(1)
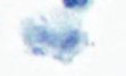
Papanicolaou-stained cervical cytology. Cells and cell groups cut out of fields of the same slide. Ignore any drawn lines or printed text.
This shows Trichomonas vaginalis.
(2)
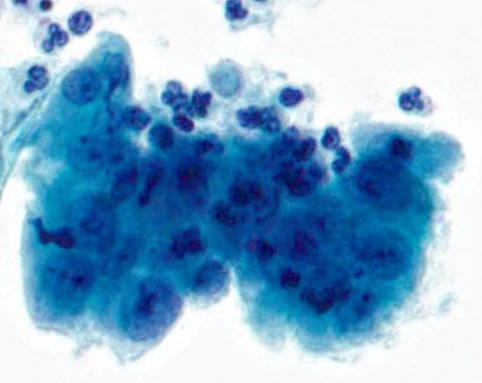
This shows squamous metaplasia.